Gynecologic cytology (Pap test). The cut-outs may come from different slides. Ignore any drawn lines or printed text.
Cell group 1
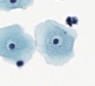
Superficial squamous cell(s).
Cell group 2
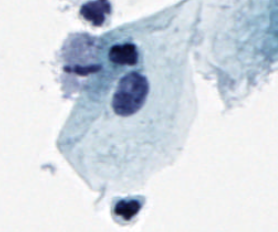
Seen here: intermediate squamous cell(s) (category: normal cellular component).
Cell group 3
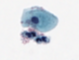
Read as intermediate squamous cell(s).
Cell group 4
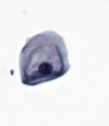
The finding here is low-grade squamous intraepithelial lesion (LSIL).
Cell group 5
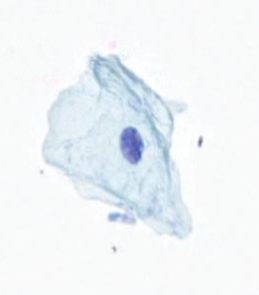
This shows intermediate squamous cell(s).
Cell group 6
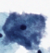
Gardnerella vaginalis.
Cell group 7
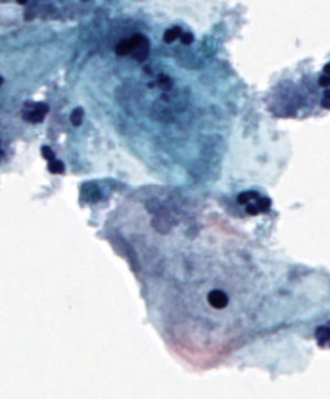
Gardnerella vaginalis.
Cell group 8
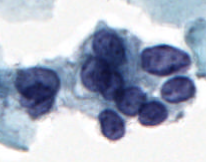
High-grade squamous intraepithelial lesion (HSIL).